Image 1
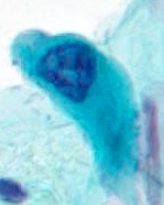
Pap test, light microscopy.
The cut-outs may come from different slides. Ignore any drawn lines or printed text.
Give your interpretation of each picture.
Read as atypical squamous cells, cannot exclude HSIL (ASC-H).
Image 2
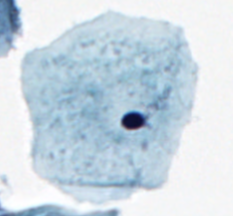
Read as superficial squamous cell(s).
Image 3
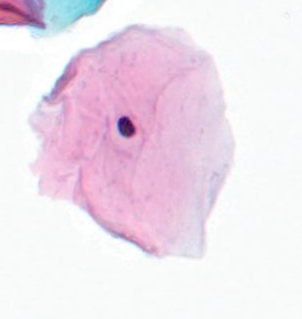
This shows superficial squamous cell(s).